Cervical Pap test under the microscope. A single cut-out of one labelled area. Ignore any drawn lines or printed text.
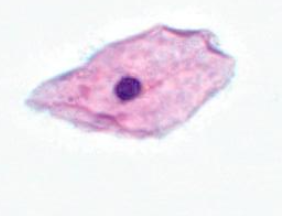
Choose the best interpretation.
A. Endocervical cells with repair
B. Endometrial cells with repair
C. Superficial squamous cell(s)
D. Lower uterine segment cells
C. Superficial squamous cell(s)